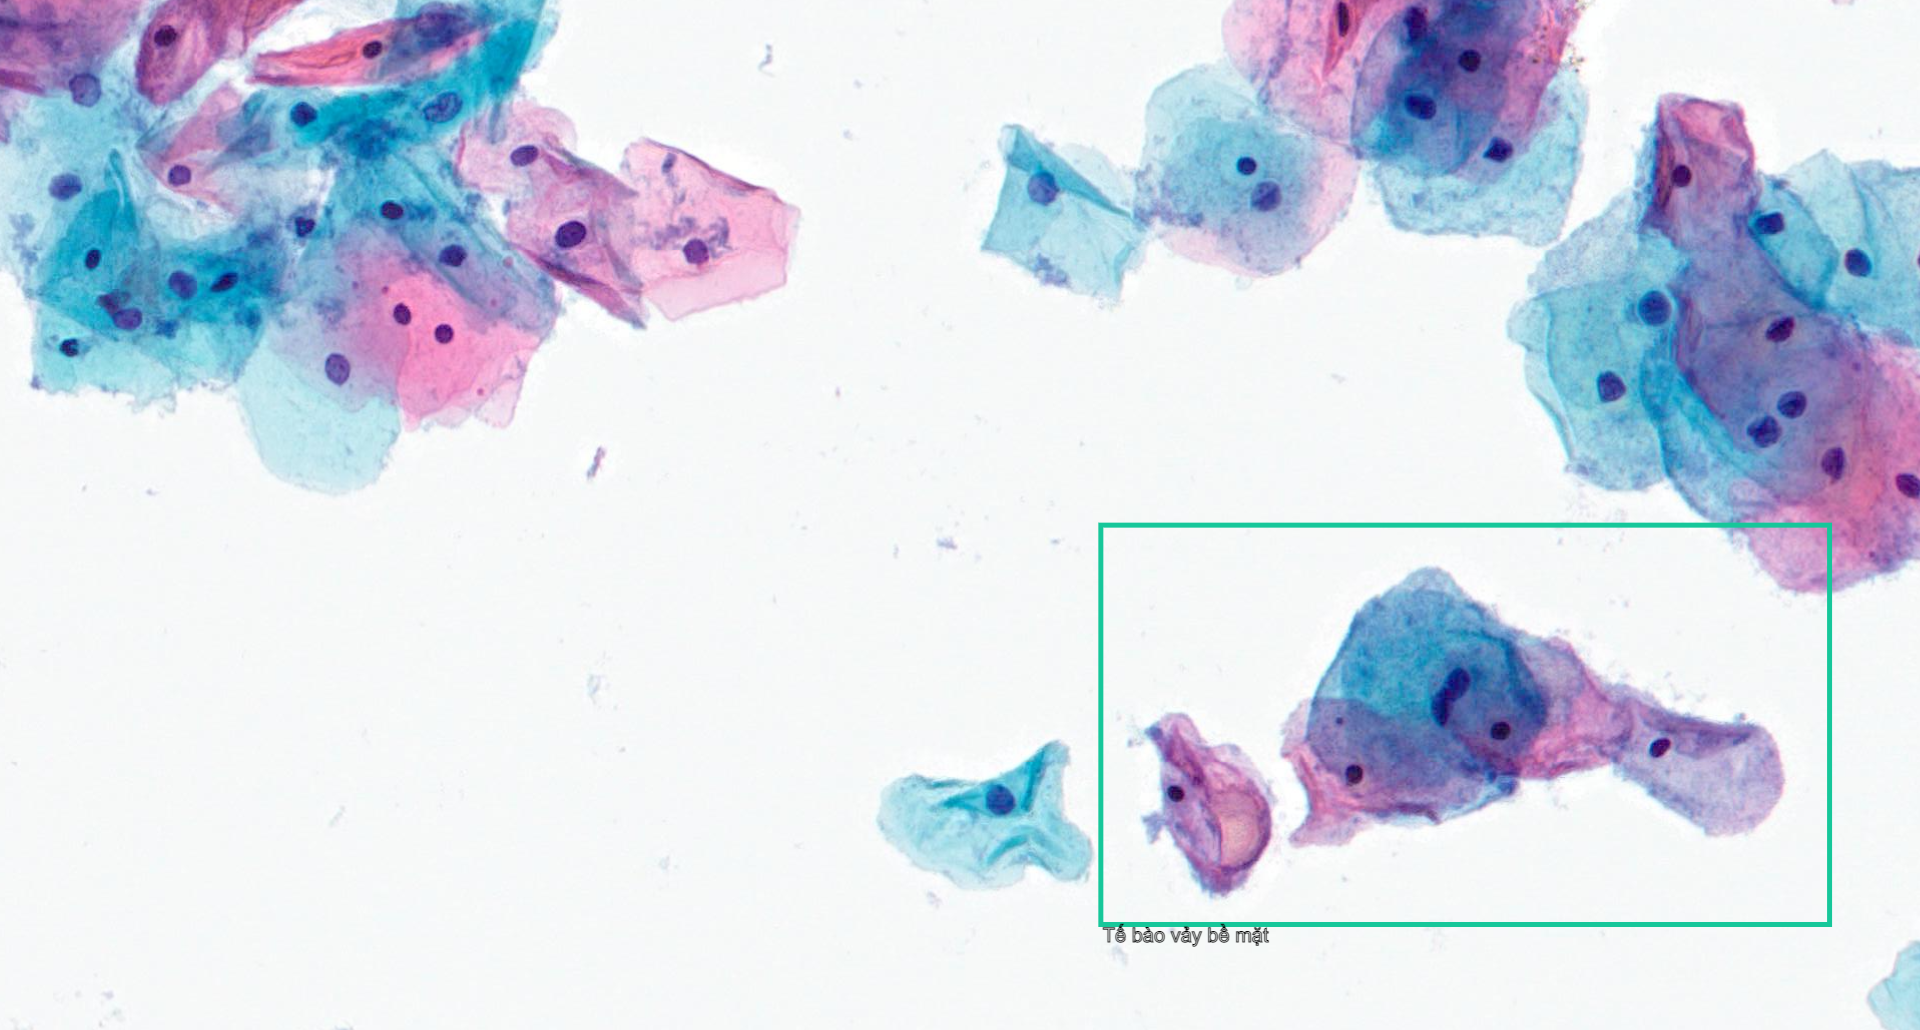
Gynecologic cytology (Pap test).
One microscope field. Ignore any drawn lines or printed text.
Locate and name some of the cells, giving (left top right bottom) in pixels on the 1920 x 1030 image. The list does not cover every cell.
Superficial squamous cell(s) at (187 250 458 568)
Superficial squamous cell(s) at (451 42 835 379)
Intermediate squamous cell(s) at (844 710 1110 945)
Intermediate squamous cell(s) at (927 33 1378 417)
Superficial squamous cell(s) at (1101 525 1830 924)
Superficial squamous cell(s) at (1502 54 1918 604)